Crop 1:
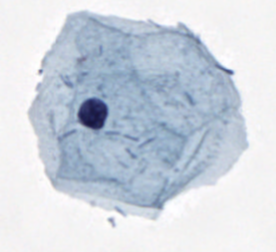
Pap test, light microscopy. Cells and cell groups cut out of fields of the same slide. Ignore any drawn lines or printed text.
Finding: intermediate squamous cell(s)
Category: normal cellular component
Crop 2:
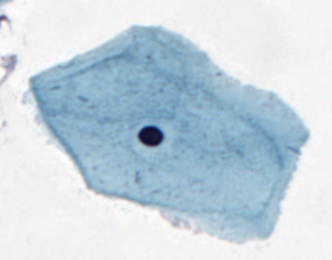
Finding: intermediate squamous cell(s)
Category: normal cellular component
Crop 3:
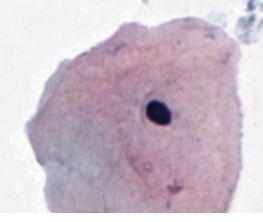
Finding: superficial squamous cell(s)
Category: normal cellular component